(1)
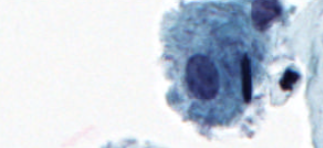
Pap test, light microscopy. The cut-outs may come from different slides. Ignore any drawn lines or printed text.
Interpretation: squamous metaplasia.
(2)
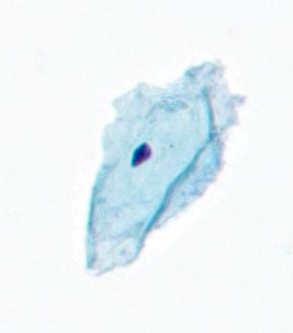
This shows superficial squamous cell(s).